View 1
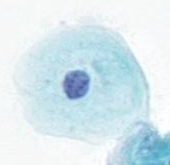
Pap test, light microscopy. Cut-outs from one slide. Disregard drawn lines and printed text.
Intermediate squamous cell(s). Category: normal cellular component.
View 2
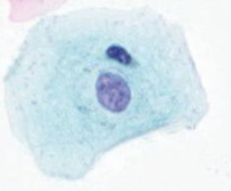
This shows intermediate squamous cell(s).
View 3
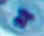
Read as polymorphonuclear neutrophil(s).
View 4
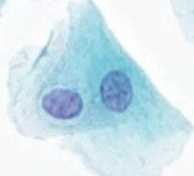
This shows intermediate squamous cell(s).
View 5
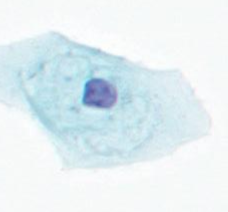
Read as intermediate squamous cell(s).
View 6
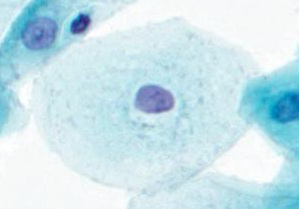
Read as squamous cell(s) with a perinuclear halo.